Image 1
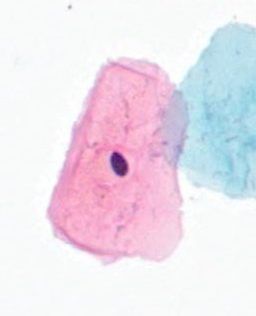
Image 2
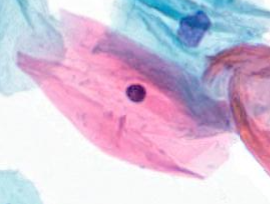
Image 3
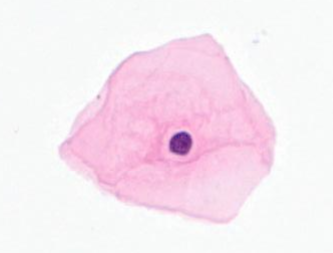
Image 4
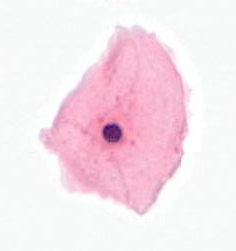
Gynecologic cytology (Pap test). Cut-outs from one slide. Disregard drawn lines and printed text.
Image 1: superficial squamous cell(s)
Image 2: superficial squamous cell(s)
Image 3: superficial squamous cell(s)
Image 4: superficial squamous cell(s)